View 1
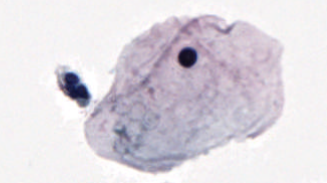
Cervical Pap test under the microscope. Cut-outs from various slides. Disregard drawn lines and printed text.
Superficial squamous cell(s).
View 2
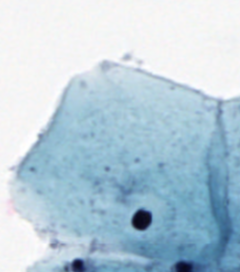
Interpretation: superficial squamous cell(s).
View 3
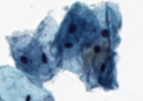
This shows shift in flora suggestive of bacterial vaginosis.